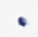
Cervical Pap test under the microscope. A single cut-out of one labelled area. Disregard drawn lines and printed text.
Finding: polymorphonuclear neutrophil(s)